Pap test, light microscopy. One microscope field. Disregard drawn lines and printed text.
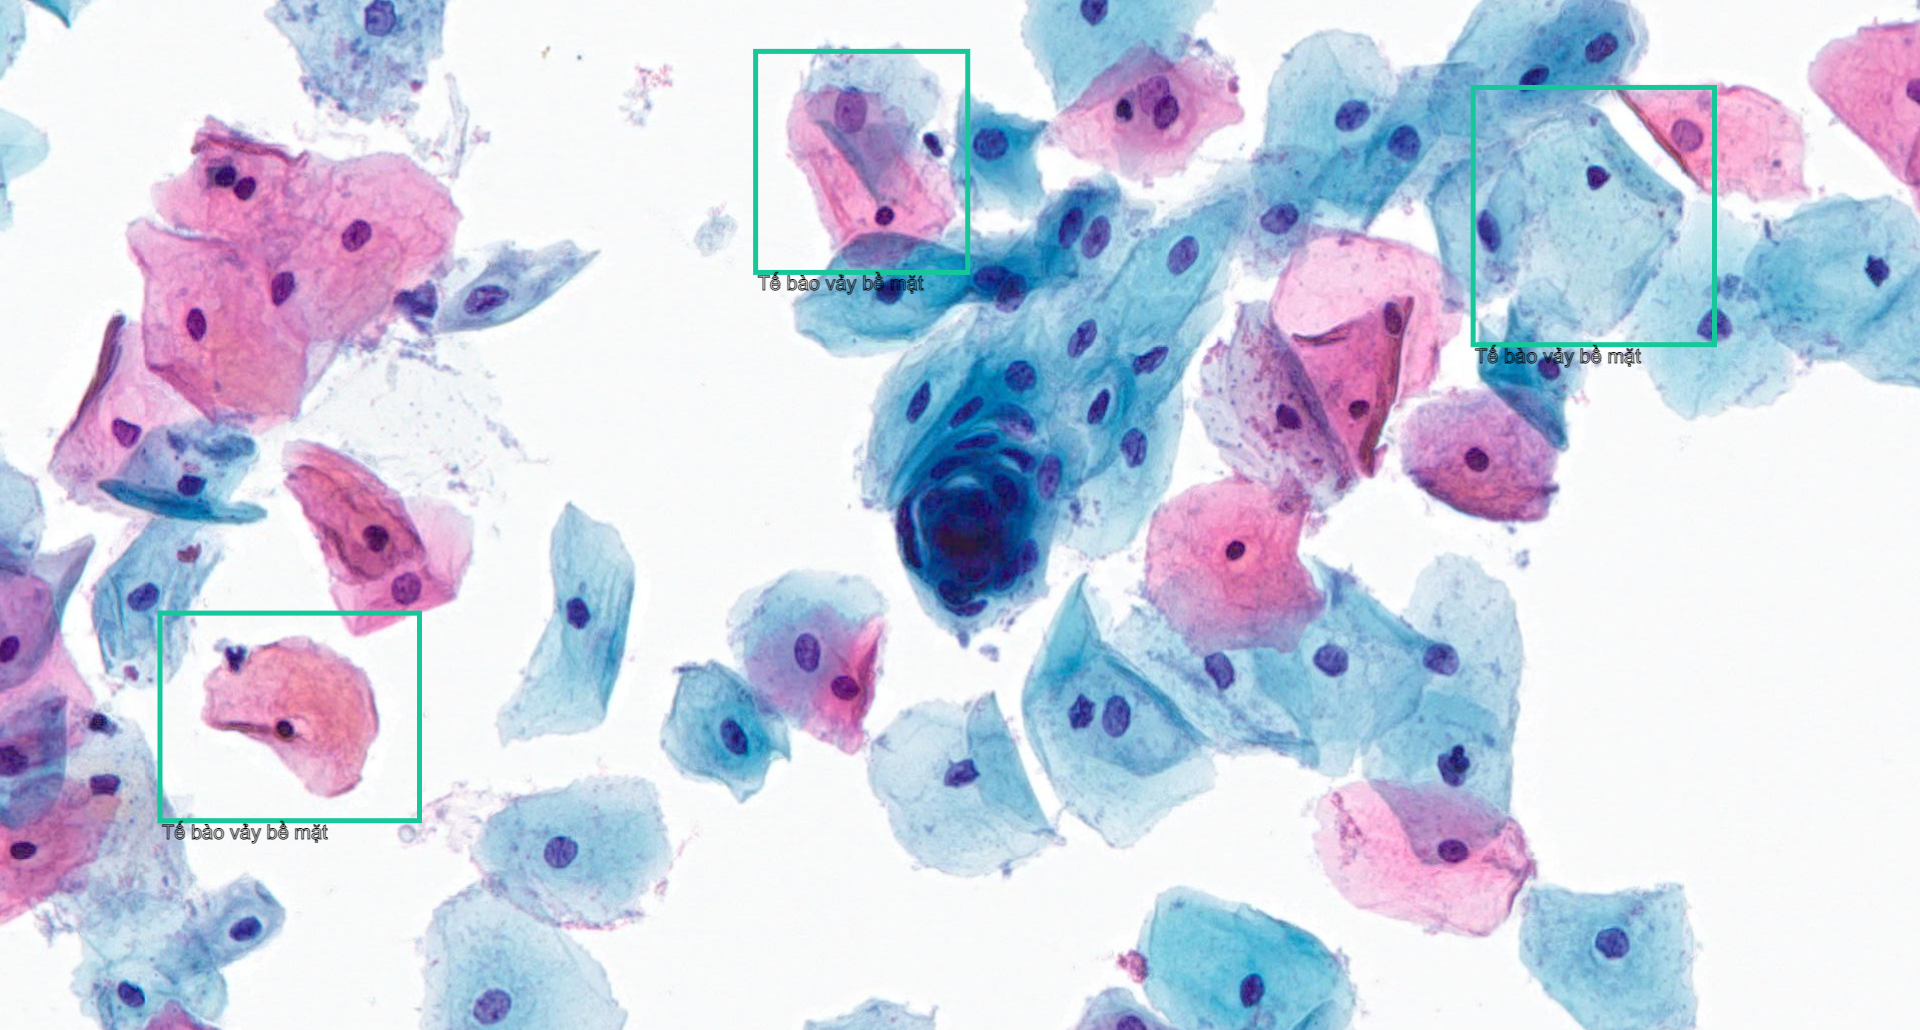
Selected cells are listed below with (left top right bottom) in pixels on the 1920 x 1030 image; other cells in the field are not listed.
- (160 613 419 821): superficial squamous cell(s)
- (756 51 968 272): LSIL
- (857 322 1119 649): LSIL
- (1191 209 1629 548): superficial squamous cell(s)
- (1473 87 1715 345): superficial squamous cell(s)